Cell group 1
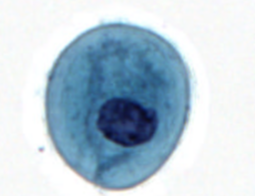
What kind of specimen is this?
Cervical cytology, Papanicolaou stain.
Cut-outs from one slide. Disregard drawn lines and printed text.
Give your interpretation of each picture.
Read as parabasal cell(s).
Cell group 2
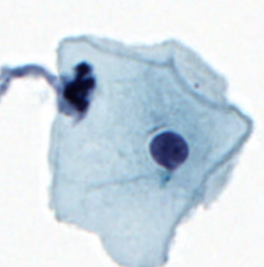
Interpretation: intermediate squamous cell(s).
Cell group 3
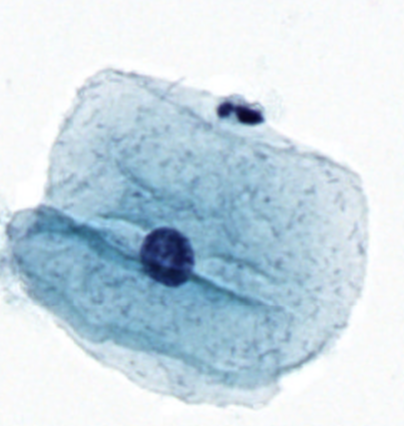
Read as intermediate squamous cell(s).
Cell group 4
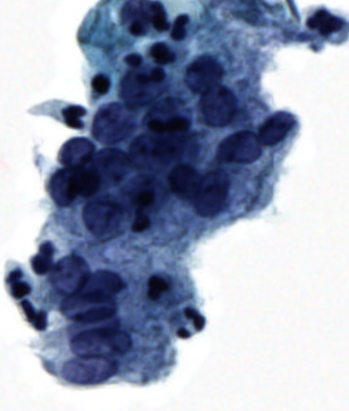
Read as endocervical glandular cell(s).
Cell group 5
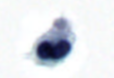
The finding here is polymorphonuclear neutrophil(s).